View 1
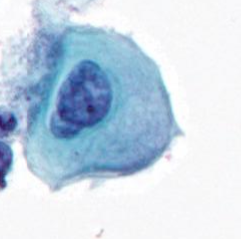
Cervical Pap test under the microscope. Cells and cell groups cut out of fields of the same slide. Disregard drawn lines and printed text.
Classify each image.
Seen here: ASC-H (category: epithelial cell abnormality, squamous).
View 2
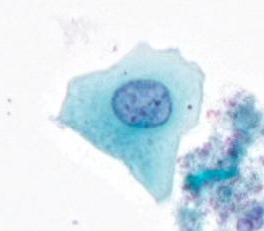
This shows atypical squamous cells of undetermined significance (ASC-US).
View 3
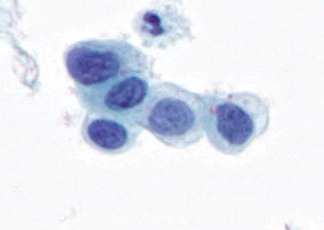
The finding here is high-grade squamous intraepithelial lesion (HSIL).